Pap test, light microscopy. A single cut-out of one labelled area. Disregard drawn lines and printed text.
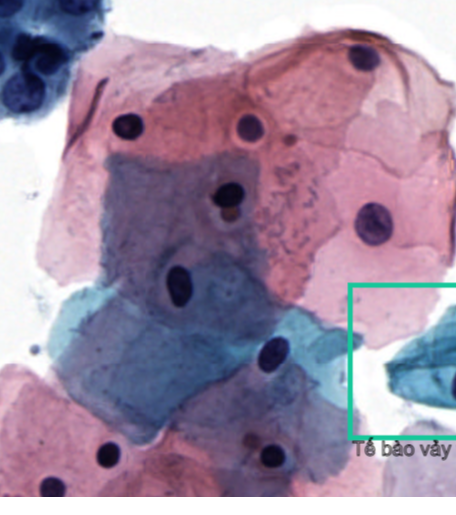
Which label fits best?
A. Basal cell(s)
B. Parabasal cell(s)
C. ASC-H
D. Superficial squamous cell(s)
D. Superficial squamous cell(s)